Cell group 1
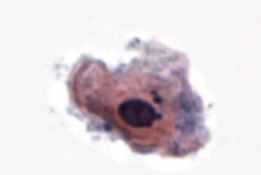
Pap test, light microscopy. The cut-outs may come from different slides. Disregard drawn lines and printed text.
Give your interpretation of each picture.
ASC-US.
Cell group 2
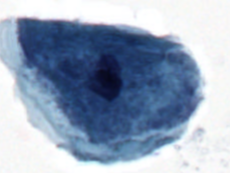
This shows intermediate squamous cell(s).
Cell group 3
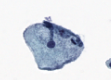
Seen here: intermediate squamous cell(s) (category: normal cellular component).
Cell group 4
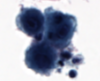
The finding here is HSV-infected cell(s).
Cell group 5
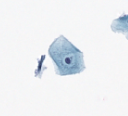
Interpretation: squamous cell(s) with a perinuclear halo.